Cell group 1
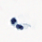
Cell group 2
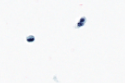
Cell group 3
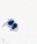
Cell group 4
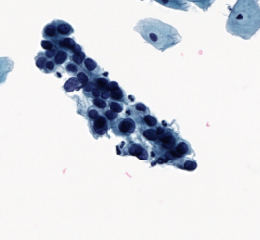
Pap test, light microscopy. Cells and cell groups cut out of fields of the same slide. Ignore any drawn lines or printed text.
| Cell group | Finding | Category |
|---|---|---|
| 1 | neutrophil(s) | - |
| 2 | neutrophil(s) | - |
| 3 | neutrophil(s) | - |
| 4 | high-grade squamous intraepithelial lesion (HSIL) | epithelial cell abnormality, squamous |